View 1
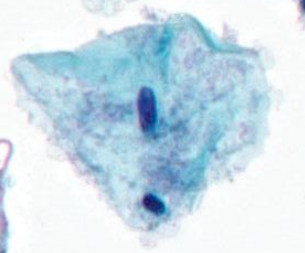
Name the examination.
Papanicolaou-stained cervical cytology.
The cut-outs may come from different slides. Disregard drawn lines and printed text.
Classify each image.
This shows intermediate squamous cell(s).
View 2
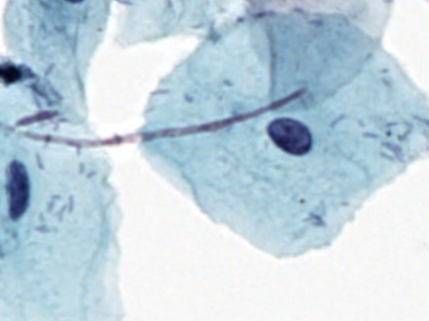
Interpretation: Candida spp.
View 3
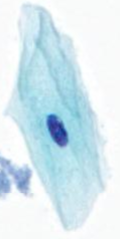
Superficial squamous cell(s). Category: normal cellular component.
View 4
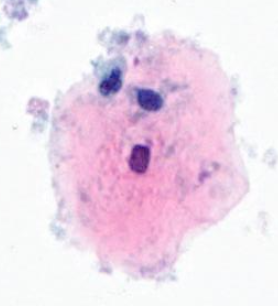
Read as superficial squamous cell(s).
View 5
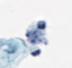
Interpretation: Trichomonas vaginalis.
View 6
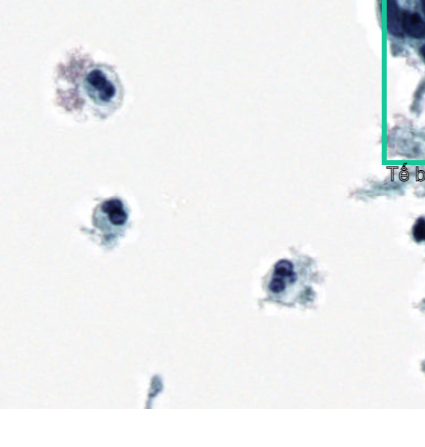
Polymorphonuclear neutrophil(s).
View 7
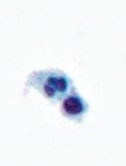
Polymorphonuclear neutrophil(s).
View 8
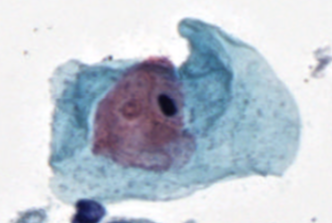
Read as superficial squamous cell(s).